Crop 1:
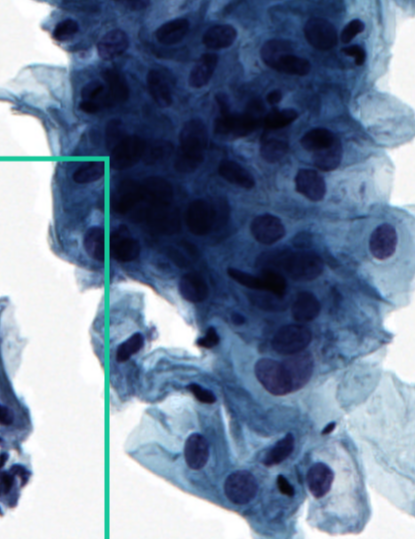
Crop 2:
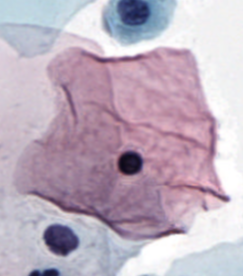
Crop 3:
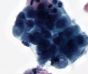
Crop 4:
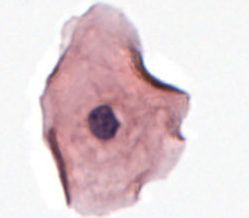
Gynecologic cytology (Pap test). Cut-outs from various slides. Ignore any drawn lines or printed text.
Crop 1: atypical squamous cells of undetermined significance (ASC-US)
Crop 2: superficial squamous cell(s)
Crop 3: endocervical cell(s)
Crop 4: superficial squamous cell(s)